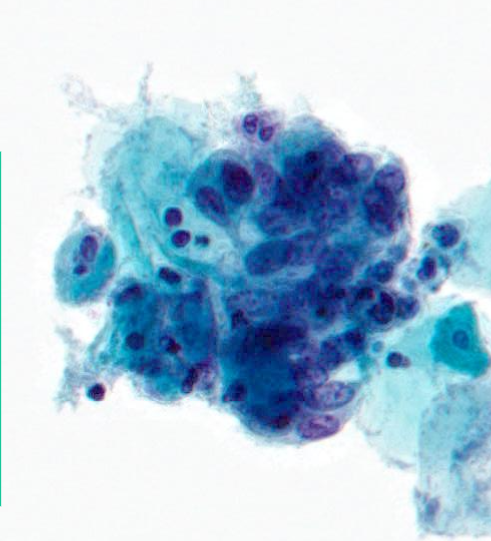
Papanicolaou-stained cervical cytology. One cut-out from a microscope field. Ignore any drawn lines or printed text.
Seen here: parabasal cell(s) (category: normal cellular component).